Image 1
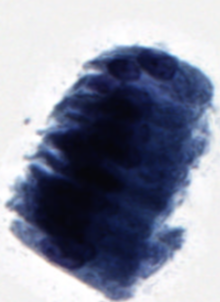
Papanicolaou-stained cervical cytology.
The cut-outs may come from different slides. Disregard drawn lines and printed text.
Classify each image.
The finding here is endocervical cell(s).
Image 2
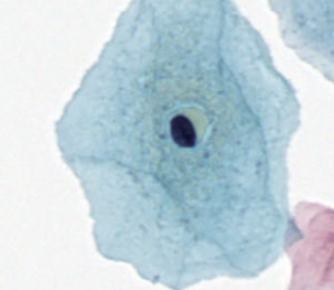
Seen here: superficial squamous cell(s) (category: normal cellular component).
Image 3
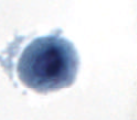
Seen here: parabasal cell(s) (category: normal cellular component).
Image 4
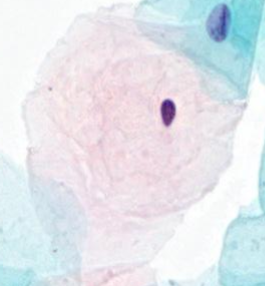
Superficial squamous cell(s). Category: normal cellular component.
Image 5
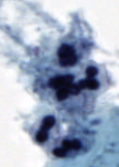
Read as polymorphonuclear neutrophil(s).